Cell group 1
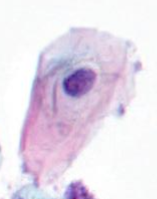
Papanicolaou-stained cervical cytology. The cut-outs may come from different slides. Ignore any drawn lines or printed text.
Superficial squamous cell(s). Category: normal cellular component.
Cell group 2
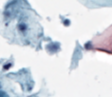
The finding here is Trichomonas vaginalis.
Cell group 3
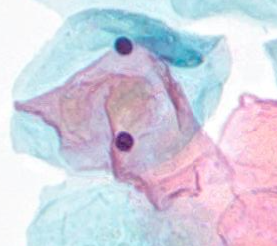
This shows superficial squamous cell(s).
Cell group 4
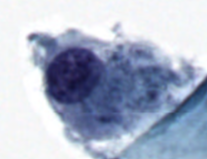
Atypical squamous cells, cannot exclude HSIL (ASC-H).
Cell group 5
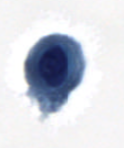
This shows parabasal cell(s).
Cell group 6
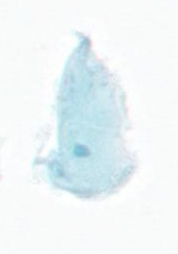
The finding here is superficial squamous cell(s).
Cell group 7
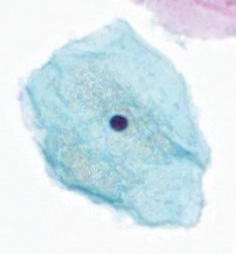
Seen here: superficial squamous cell(s) (category: normal cellular component).
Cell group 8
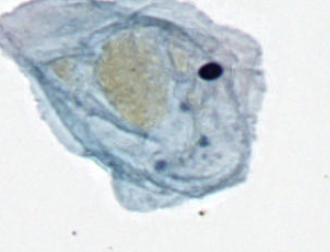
Read as superficial squamous cell(s).